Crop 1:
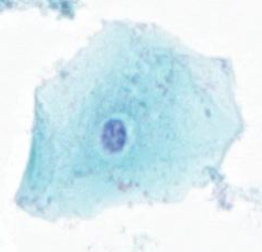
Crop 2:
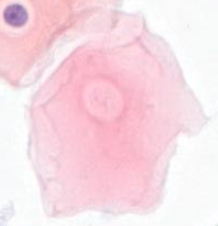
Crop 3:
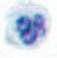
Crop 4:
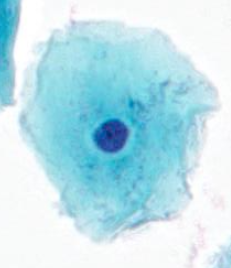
Cervical cytology, Papanicolaou stain.
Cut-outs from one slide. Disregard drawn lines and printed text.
Crop 1: intermediate squamous cell(s)
Crop 2: superficial squamous cell(s)
Crop 3: neutrophil(s)
Crop 4: intermediate squamous cell(s)